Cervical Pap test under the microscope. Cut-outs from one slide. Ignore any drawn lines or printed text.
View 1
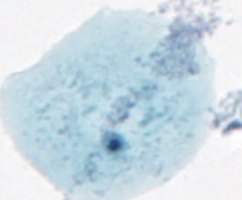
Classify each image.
This shows superficial squamous cell(s).
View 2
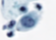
Interpretation: intermediate squamous cell(s).
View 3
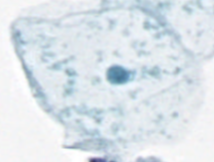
Seen here: superficial squamous cell(s) (category: normal cellular component).
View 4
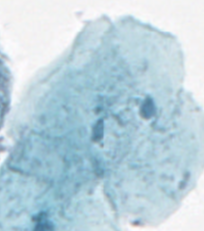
This shows superficial squamous cell(s).